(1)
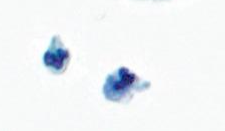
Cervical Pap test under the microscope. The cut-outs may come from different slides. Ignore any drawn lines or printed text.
Read as neutrophil(s).
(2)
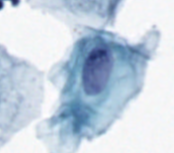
Intermediate squamous cell(s). Category: normal cellular component.
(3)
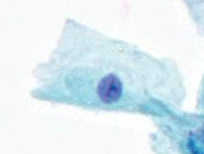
Intermediate squamous cell(s). Category: normal cellular component.
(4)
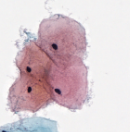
Interpretation: superficial squamous cell(s).
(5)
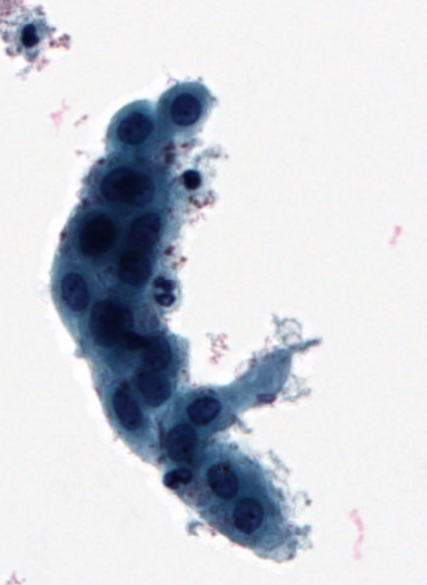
Read as squamous metaplasia.
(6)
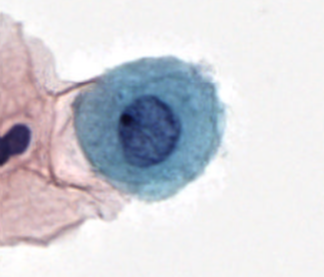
Seen here: parabasal cell(s) (category: normal cellular component).
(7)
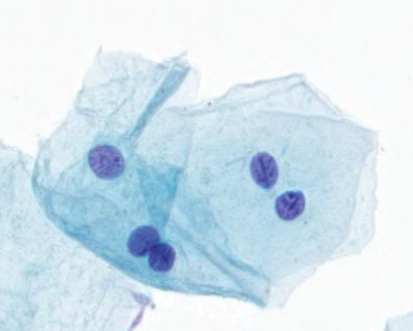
Interpretation: intermediate squamous cell(s).
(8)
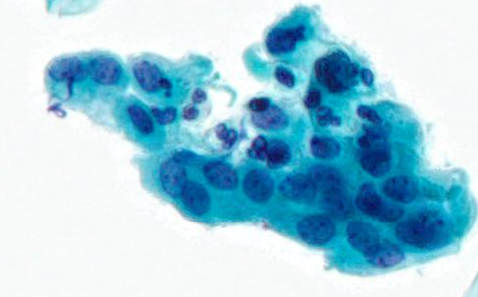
This shows squamous metaplasia.